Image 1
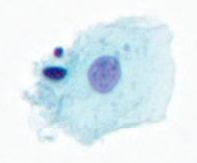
Cervical Pap test under the microscope.
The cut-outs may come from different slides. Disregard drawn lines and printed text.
Read as intermediate squamous cell(s).
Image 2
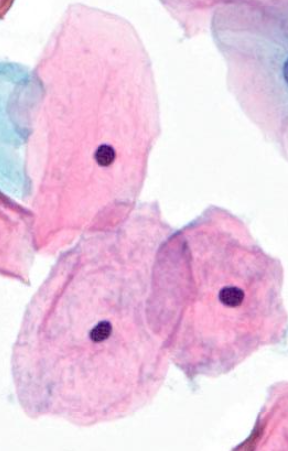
Read as superficial squamous cell(s).
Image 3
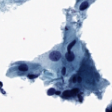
This shows intermediate squamous cell(s).